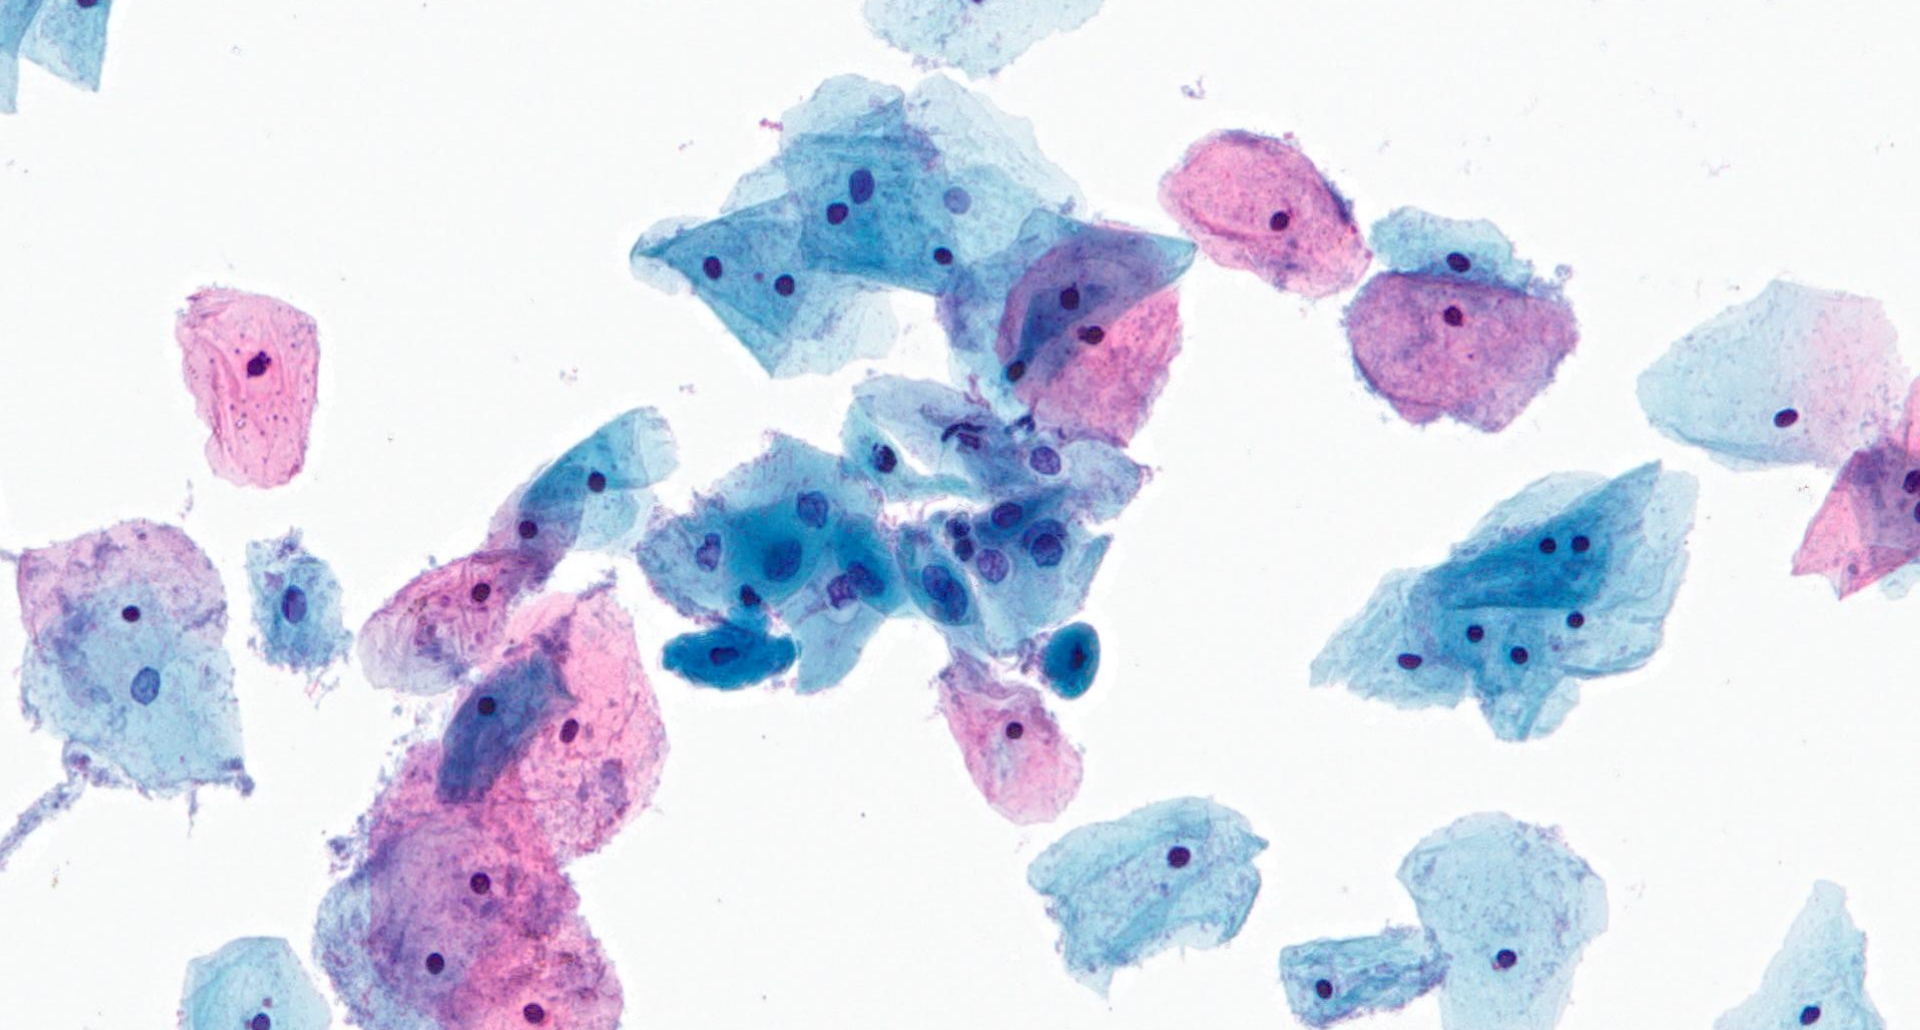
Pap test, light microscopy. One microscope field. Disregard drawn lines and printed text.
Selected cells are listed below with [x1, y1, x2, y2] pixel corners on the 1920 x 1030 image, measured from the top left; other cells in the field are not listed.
- [145, 253, 351, 507]: superficial squamous cell(s)
- [211, 515, 377, 687]: Gardnerella vaginalis (shift in flora suggestive of bacterial vaginosis)
- [628, 423, 915, 718]: squamous metaplasia
- [1003, 780, 1314, 994]: superficial squamous cell(s)
- [1149, 100, 1399, 340]: superficial squamous cell(s)